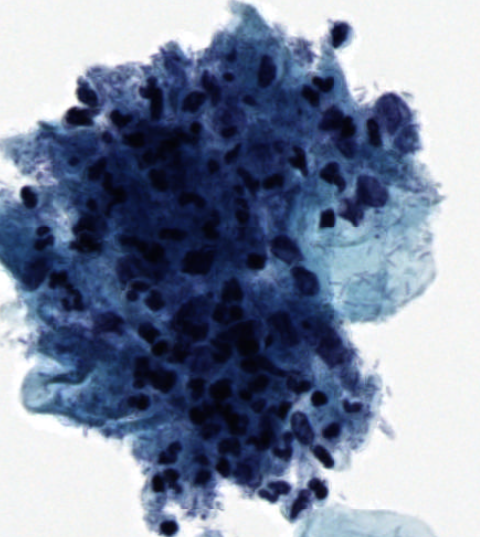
Papanicolaou-stained cervical cytology.
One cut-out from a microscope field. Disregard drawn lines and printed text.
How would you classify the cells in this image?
The finding here is neutrophil(s).